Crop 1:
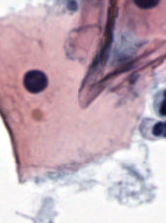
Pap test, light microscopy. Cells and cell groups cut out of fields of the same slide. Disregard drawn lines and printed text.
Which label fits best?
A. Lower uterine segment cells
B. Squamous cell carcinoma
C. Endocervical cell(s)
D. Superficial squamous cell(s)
D. Superficial squamous cell(s)
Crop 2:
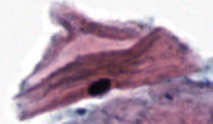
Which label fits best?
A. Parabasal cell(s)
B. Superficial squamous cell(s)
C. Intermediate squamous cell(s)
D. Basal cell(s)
B. Superficial squamous cell(s)
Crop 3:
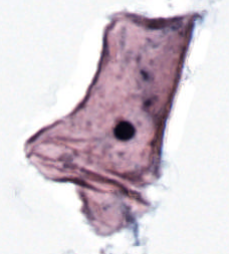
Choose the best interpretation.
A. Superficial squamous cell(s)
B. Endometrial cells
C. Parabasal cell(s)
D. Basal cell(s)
A. Superficial squamous cell(s)